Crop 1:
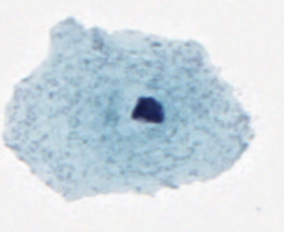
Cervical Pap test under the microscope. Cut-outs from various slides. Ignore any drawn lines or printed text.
Interpretation: superficial squamous cell(s).
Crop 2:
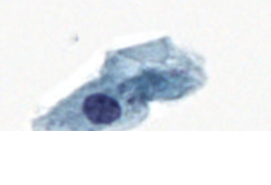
Intermediate squamous cell(s).
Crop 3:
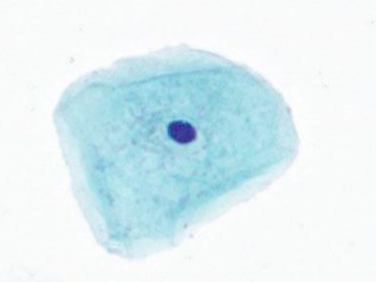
Interpretation: superficial squamous cell(s).
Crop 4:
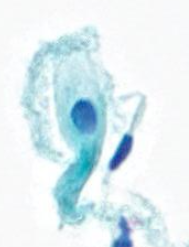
Read as squamous metaplasia.
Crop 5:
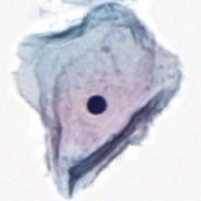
Interpretation: superficial squamous cell(s).
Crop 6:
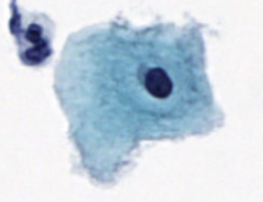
Seen here: intermediate squamous cell(s) (category: normal cellular component).
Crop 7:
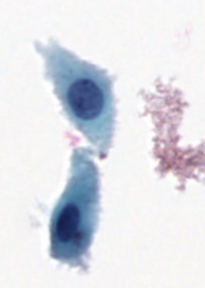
Read as squamous metaplasia.
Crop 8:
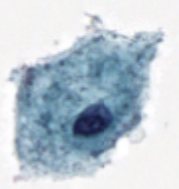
Interpretation: intermediate squamous cell(s).